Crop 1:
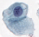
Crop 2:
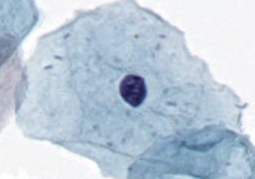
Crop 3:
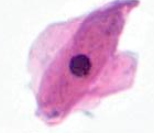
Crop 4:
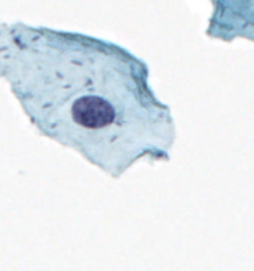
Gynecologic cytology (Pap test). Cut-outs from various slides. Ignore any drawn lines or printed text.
Crop 1: LSIL
Crop 2: intermediate squamous cell(s)
Crop 3: superficial squamous cell(s)
Crop 4: intermediate squamous cell(s)